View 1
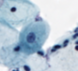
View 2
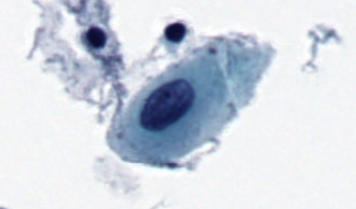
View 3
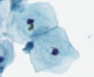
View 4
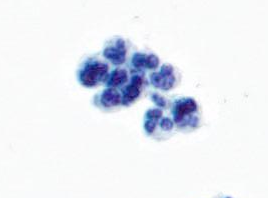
Cervical cytology, Papanicolaou stain.
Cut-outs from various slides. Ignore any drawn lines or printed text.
View 1: parabasal cell(s)
View 2: atypical squamous cells of undetermined significance (ASC-US)
View 3: superficial squamous cell(s)
View 4: neutrophil(s)